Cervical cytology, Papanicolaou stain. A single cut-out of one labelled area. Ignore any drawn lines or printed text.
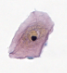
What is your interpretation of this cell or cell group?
Seen here: superficial squamous cell(s) (category: normal cellular component).